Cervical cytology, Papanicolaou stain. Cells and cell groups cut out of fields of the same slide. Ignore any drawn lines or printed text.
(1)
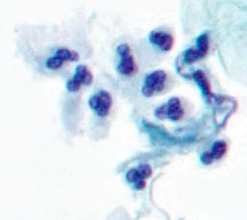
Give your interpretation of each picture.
The finding here is polymorphonuclear neutrophil(s).
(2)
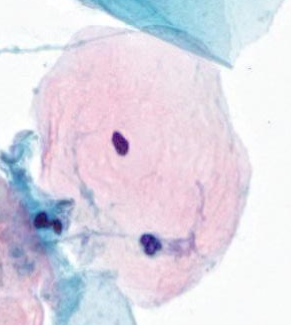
Seen here: superficial squamous cell(s) (category: normal cellular component).
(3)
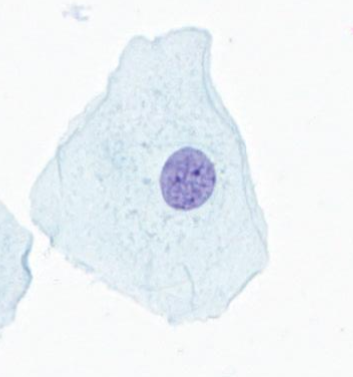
Seen here: intermediate squamous cell(s) (category: normal cellular component).
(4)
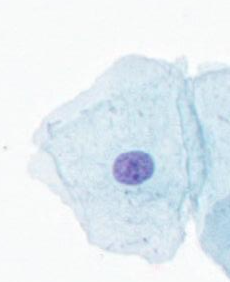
The finding here is intermediate squamous cell(s).
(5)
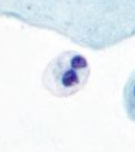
Interpretation: polymorphonuclear neutrophil(s).
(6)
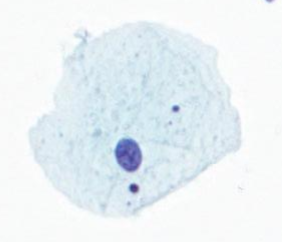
Intermediate squamous cell(s). Category: normal cellular component.